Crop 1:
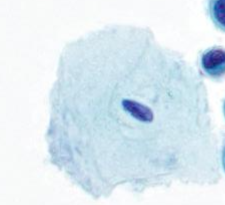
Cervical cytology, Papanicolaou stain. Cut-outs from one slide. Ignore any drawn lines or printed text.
Superficial squamous cell(s).
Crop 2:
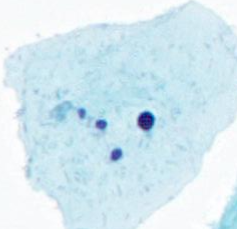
This shows superficial squamous cell(s).
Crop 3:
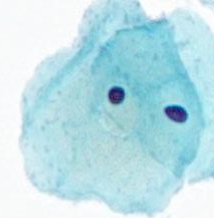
Superficial squamous cell(s). Category: normal cellular component.
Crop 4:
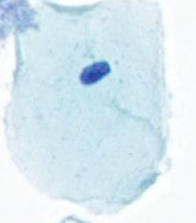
The finding here is superficial squamous cell(s).
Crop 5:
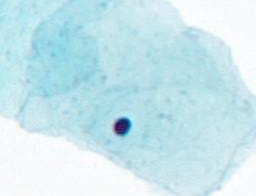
The finding here is superficial squamous cell(s).